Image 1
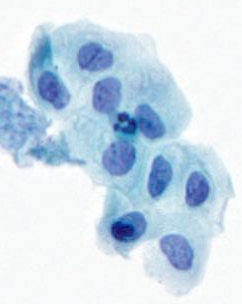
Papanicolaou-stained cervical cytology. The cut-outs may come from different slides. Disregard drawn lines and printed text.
Interpretation: low-grade squamous intraepithelial lesion (LSIL).
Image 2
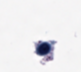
Read as ASC-H.